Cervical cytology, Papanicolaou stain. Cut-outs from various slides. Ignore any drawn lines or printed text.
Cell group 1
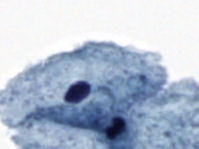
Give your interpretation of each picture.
Read as superficial squamous cell(s).
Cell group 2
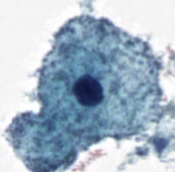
Intermediate squamous cell(s). Category: normal cellular component.